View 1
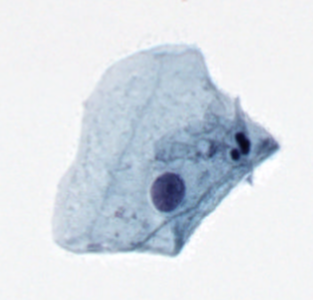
Pap test, light microscopy.
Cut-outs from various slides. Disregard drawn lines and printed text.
Intermediate squamous cell(s). Category: normal cellular component.
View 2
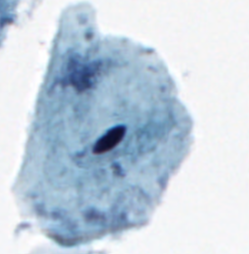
Read as superficial squamous cell(s).
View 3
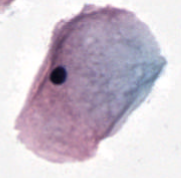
Superficial squamous cell(s).
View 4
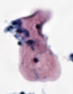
This shows superficial squamous cell(s).
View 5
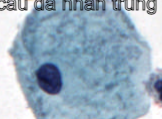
Intermediate squamous cell(s).
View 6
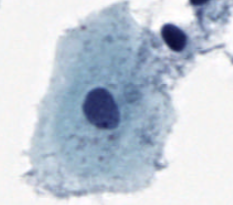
ASC-US. Category: epithelial cell abnormality, squamous.
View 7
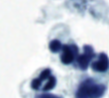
Interpretation: neutrophil(s).
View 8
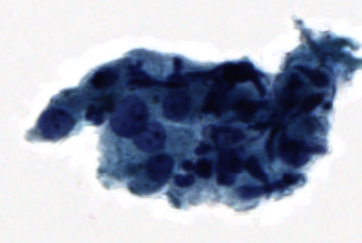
Read as endocervical glandular cell(s).